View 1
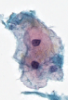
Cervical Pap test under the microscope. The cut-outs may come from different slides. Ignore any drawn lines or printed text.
Interpretation: superficial squamous cell(s).
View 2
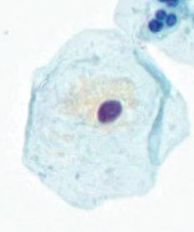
Superficial squamous cell(s).
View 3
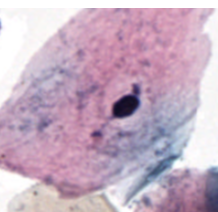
Read as superficial squamous cell(s).
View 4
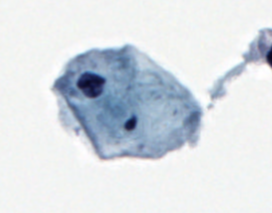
Seen here: intermediate squamous cell(s) (category: normal cellular component).
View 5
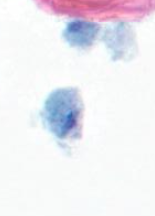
The finding here is Trichomonas vaginalis.